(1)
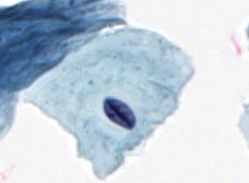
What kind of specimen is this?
Gynecologic cytology (Pap test).
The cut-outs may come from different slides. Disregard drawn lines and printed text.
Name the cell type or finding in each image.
Intermediate squamous cell(s). Category: normal cellular component.
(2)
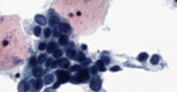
The finding here is endocervical cell(s).
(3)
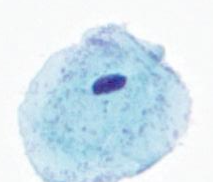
Interpretation: superficial squamous cell(s).
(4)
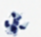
Interpretation: polymorphonuclear neutrophil(s).
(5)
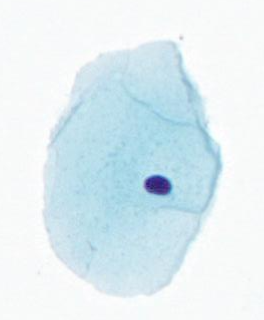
Read as superficial squamous cell(s).